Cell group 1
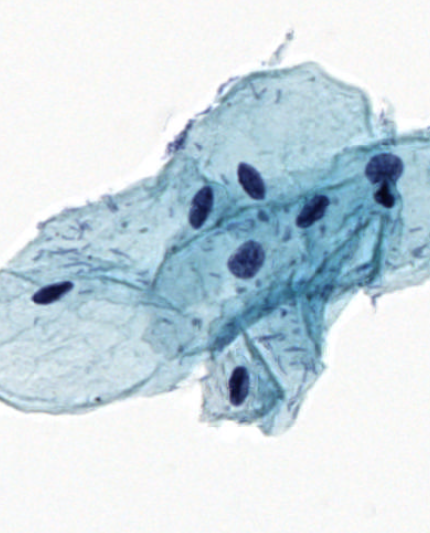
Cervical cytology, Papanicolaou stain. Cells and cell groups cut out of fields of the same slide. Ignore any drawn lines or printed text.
{"finding": "intermediate squamous cell(s)", "category": "normal cellular component"}
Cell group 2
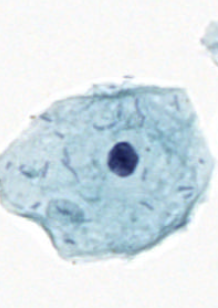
{"finding": "intermediate squamous cell(s)", "category": "normal cellular component"}
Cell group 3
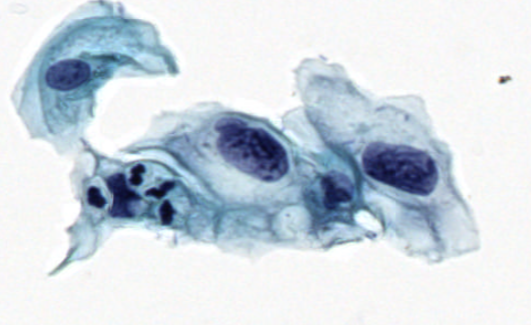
{"finding": "LSIL", "category": "epithelial cell abnormality, squamous"}